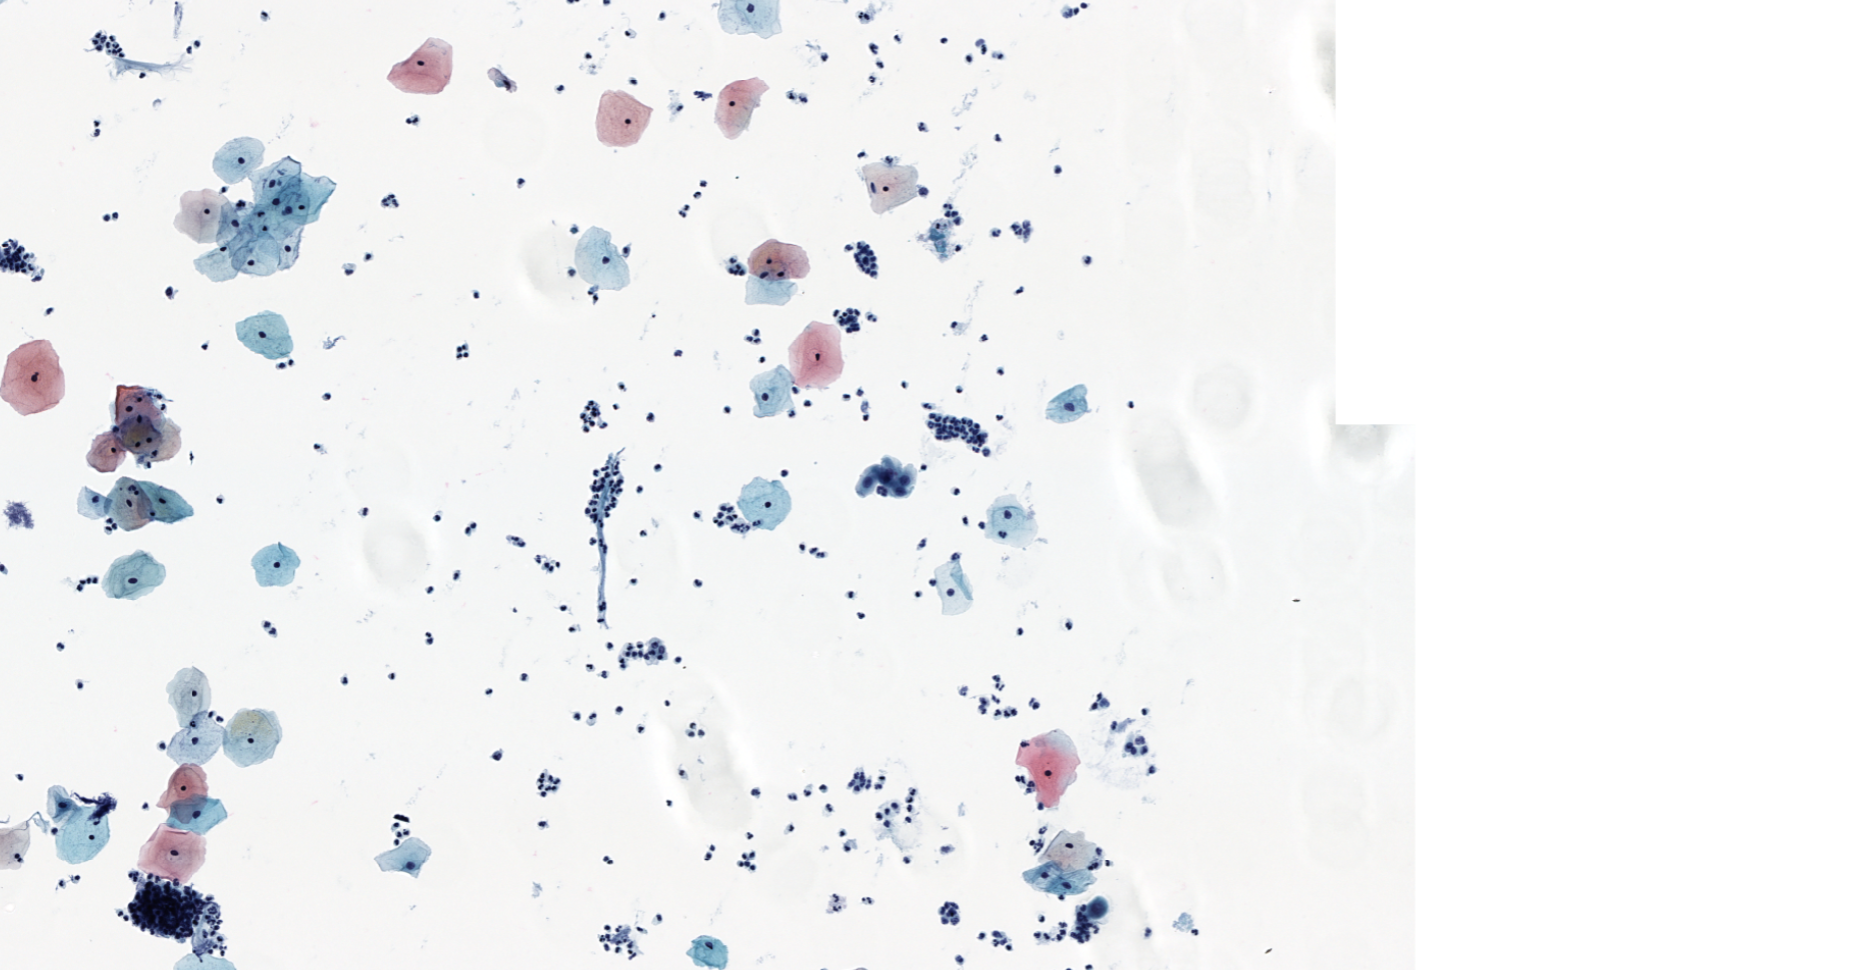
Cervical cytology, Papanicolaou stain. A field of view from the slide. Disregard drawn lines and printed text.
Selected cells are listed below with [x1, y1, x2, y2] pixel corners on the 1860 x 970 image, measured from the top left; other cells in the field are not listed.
- [849, 434, 943, 519]: parabasal cell(s)
- [1065, 878, 1126, 929]: squamous metaplasia